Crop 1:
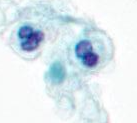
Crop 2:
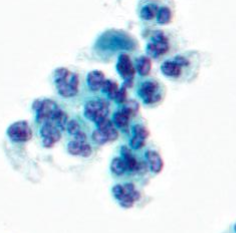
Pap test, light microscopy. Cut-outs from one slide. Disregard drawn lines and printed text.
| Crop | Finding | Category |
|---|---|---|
| 1 | neutrophil(s) | - |
| 2 | neutrophil(s) | - |